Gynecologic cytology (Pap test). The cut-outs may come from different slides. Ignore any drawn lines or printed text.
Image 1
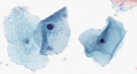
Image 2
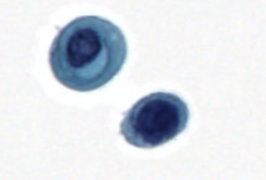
Image 1: intermediate squamous cell(s)
Image 2: ASC-H